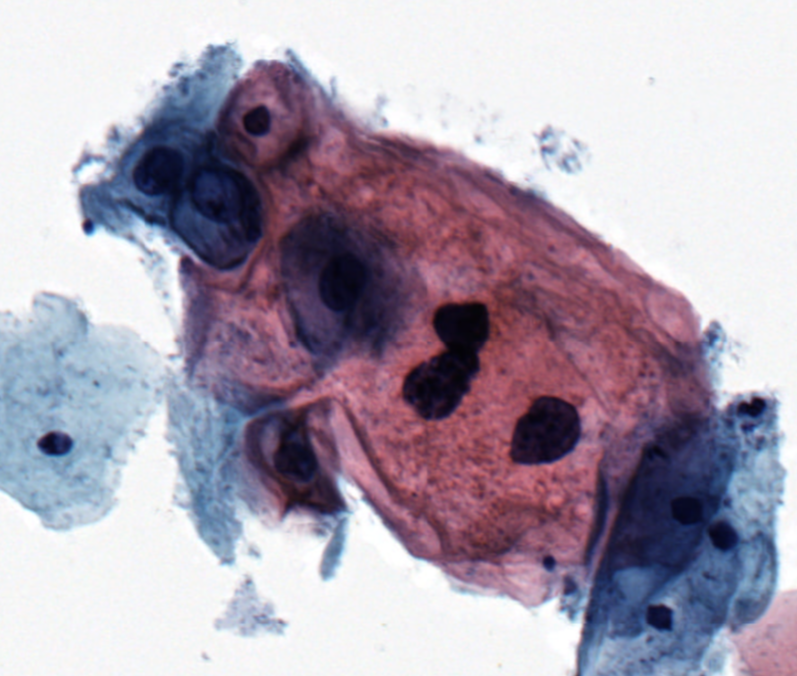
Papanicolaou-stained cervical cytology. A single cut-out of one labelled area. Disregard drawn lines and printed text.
ASC-US. Category: epithelial cell abnormality, squamous.